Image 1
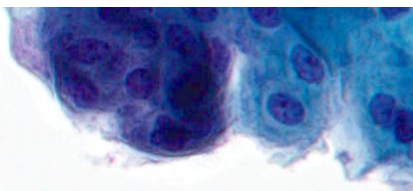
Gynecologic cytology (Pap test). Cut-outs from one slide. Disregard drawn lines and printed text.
ASC-H.
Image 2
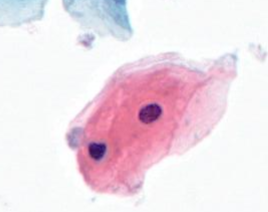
Seen here: superficial squamous cell(s) (category: normal cellular component).
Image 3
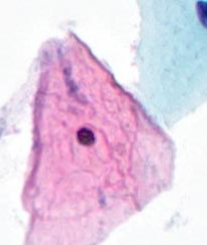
Interpretation: superficial squamous cell(s).
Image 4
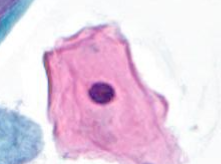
Interpretation: superficial squamous cell(s).